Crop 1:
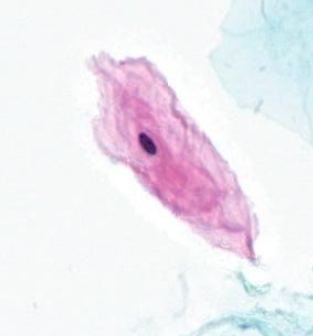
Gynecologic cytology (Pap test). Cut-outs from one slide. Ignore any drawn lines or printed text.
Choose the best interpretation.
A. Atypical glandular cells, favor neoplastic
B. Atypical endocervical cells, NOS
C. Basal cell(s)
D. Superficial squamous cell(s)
D. Superficial squamous cell(s)
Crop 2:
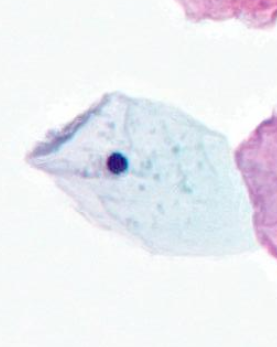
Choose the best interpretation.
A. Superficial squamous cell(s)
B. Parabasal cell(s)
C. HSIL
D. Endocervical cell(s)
A. Superficial squamous cell(s)